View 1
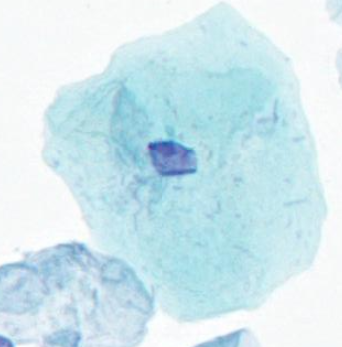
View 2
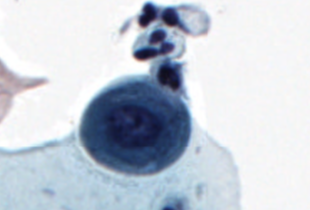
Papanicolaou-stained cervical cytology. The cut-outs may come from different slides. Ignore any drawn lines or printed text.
View 1: intermediate squamous cell(s)
View 2: squamous metaplasia